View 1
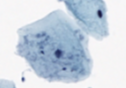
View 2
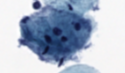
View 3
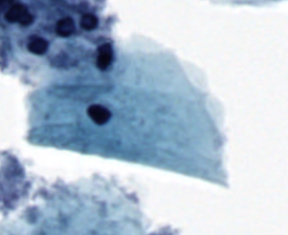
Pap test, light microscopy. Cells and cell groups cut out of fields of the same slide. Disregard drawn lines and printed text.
View 1: Gardnerella vaginalis
View 2: Gardnerella vaginalis
View 3: superficial squamous cell(s)